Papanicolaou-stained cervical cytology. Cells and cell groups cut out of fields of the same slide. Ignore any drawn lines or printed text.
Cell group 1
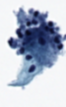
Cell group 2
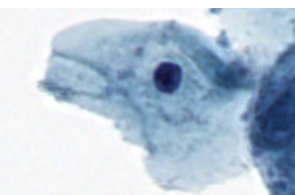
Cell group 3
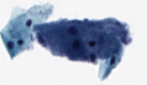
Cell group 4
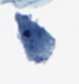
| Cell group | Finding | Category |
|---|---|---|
| 1 | Gardnerella vaginalis | organism |
| 2 | intermediate squamous cell(s) | normal cellular component |
| 3 | Gardnerella vaginalis | organism |
| 4 | Gardnerella vaginalis | organism |